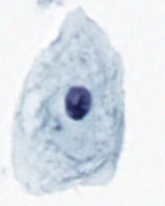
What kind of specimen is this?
Gynecologic cytology (Pap test).
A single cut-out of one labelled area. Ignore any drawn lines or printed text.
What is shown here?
Intermediate squamous cell(s).